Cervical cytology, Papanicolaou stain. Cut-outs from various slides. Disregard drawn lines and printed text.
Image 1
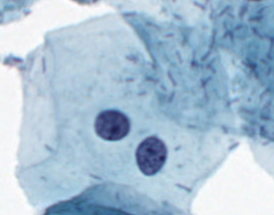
Finding: intermediate squamous cell(s)
Category: normal cellular component
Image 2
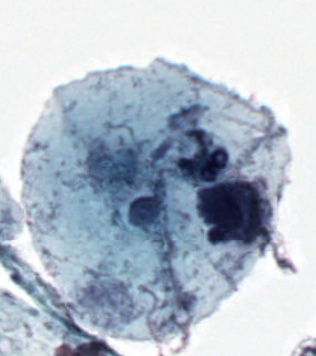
Finding: intermediate squamous cell(s)
Category: normal cellular component
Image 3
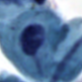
Finding: squamous metaplasia
Category: non-neoplastic finding
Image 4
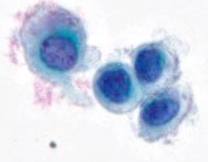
Finding: high-grade squamous intraepithelial lesion (HSIL)
Category: epithelial cell abnormality, squamous
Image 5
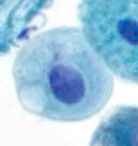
Finding: intermediate squamous cell(s)
Category: normal cellular component
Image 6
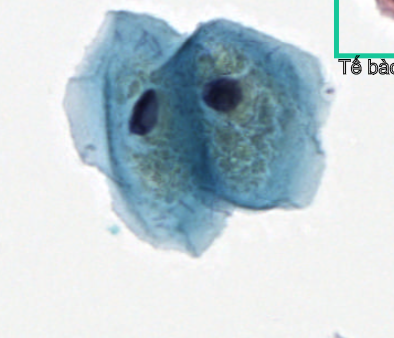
Finding: intermediate squamous cell(s)
Category: normal cellular component